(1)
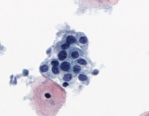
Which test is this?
Papanicolaou-stained cervical cytology.
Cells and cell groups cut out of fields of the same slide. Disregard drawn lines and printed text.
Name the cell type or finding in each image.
Read as endocervical glandular cell(s).
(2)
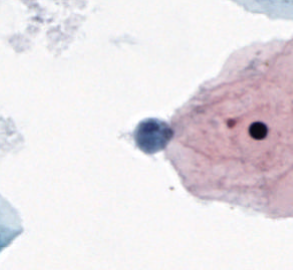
Interpretation: Trichomonas vaginalis.
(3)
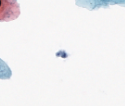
Read as Trichomonas vaginalis.
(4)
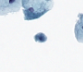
The finding here is Trichomonas vaginalis.
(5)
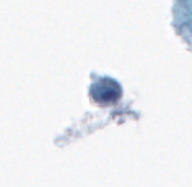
Read as Trichomonas vaginalis.